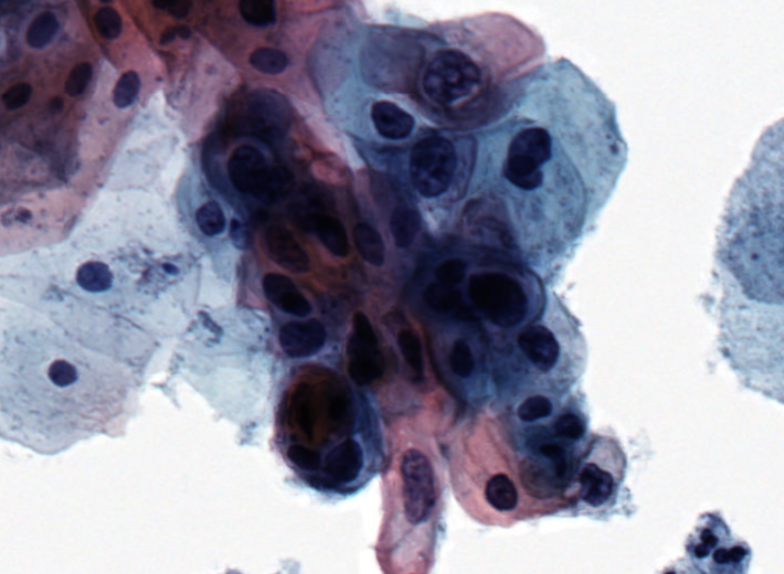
Pap test, light microscopy.
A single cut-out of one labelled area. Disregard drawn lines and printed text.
LSIL. Category: epithelial cell abnormality, squamous.